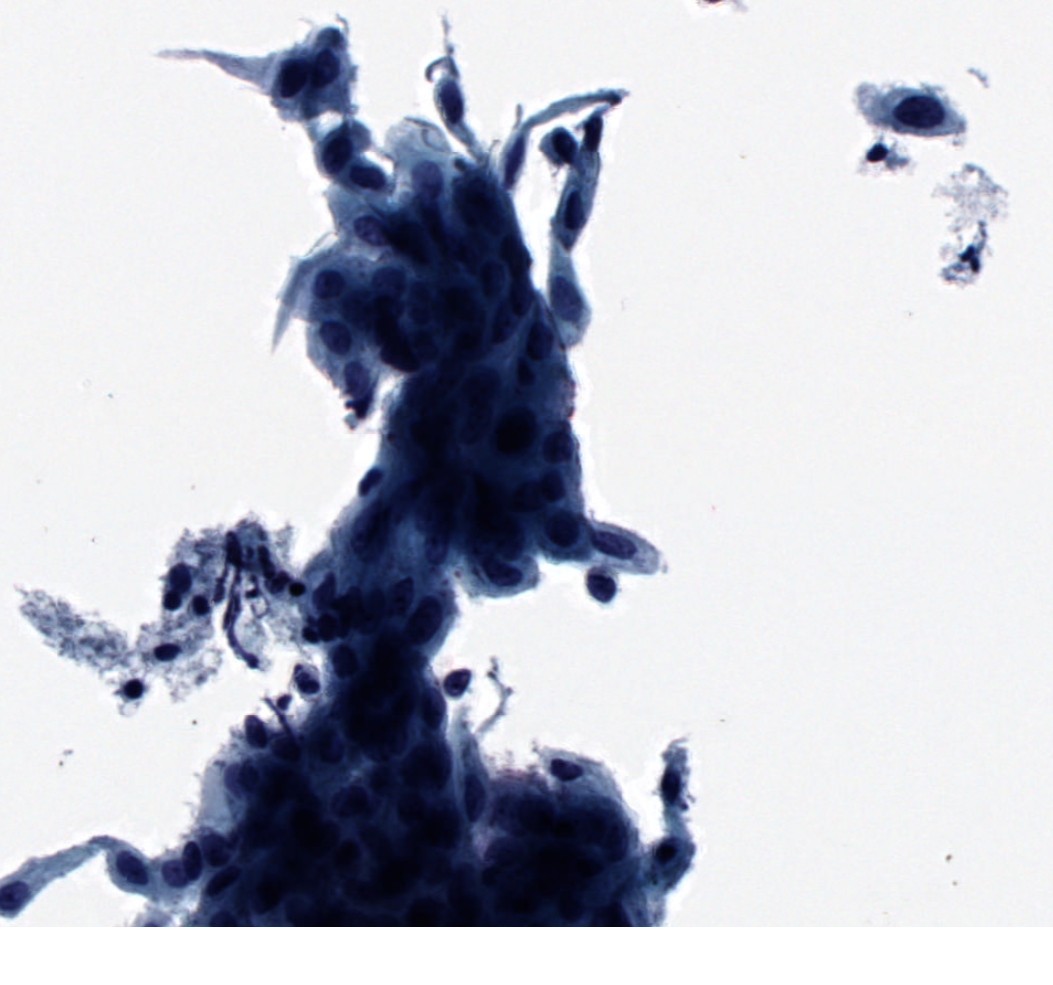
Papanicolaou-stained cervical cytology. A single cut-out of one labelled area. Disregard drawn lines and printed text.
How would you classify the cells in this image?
The finding here is parabasal cell(s).